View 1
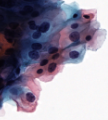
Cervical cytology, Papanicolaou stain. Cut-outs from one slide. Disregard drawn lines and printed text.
LSIL.
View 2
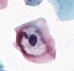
Seen here: LSIL (category: epithelial cell abnormality, squamous).
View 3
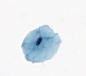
Read as intermediate squamous cell(s).